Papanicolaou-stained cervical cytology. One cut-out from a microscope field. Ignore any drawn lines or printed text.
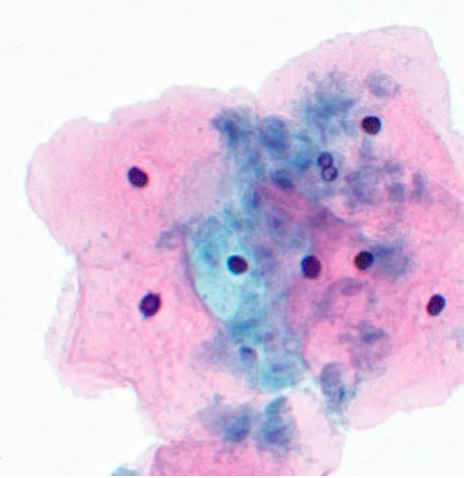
Read as Trichomonas vaginalis.